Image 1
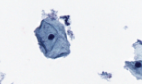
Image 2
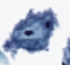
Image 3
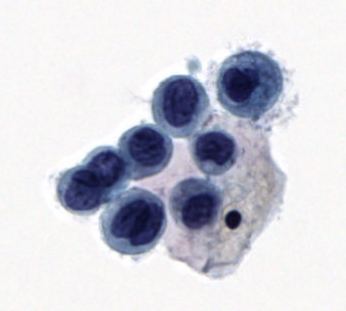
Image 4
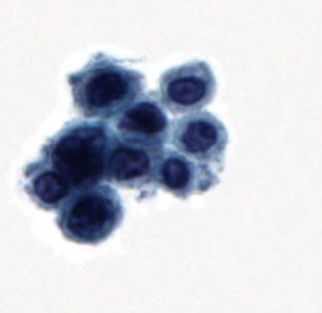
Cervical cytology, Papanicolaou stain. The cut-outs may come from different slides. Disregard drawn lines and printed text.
{"image_1": "Gardnerella vaginalis", "image_2": "Gardnerella vaginalis", "image_3": "HSIL", "image_4": "HSIL"}